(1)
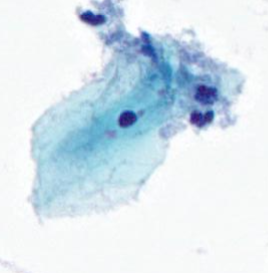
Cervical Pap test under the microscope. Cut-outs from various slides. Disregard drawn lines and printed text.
This shows superficial squamous cell(s).
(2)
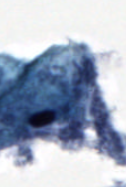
Read as superficial squamous cell(s).
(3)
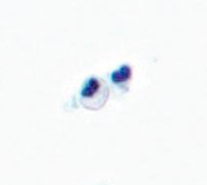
The finding here is polymorphonuclear neutrophil(s).